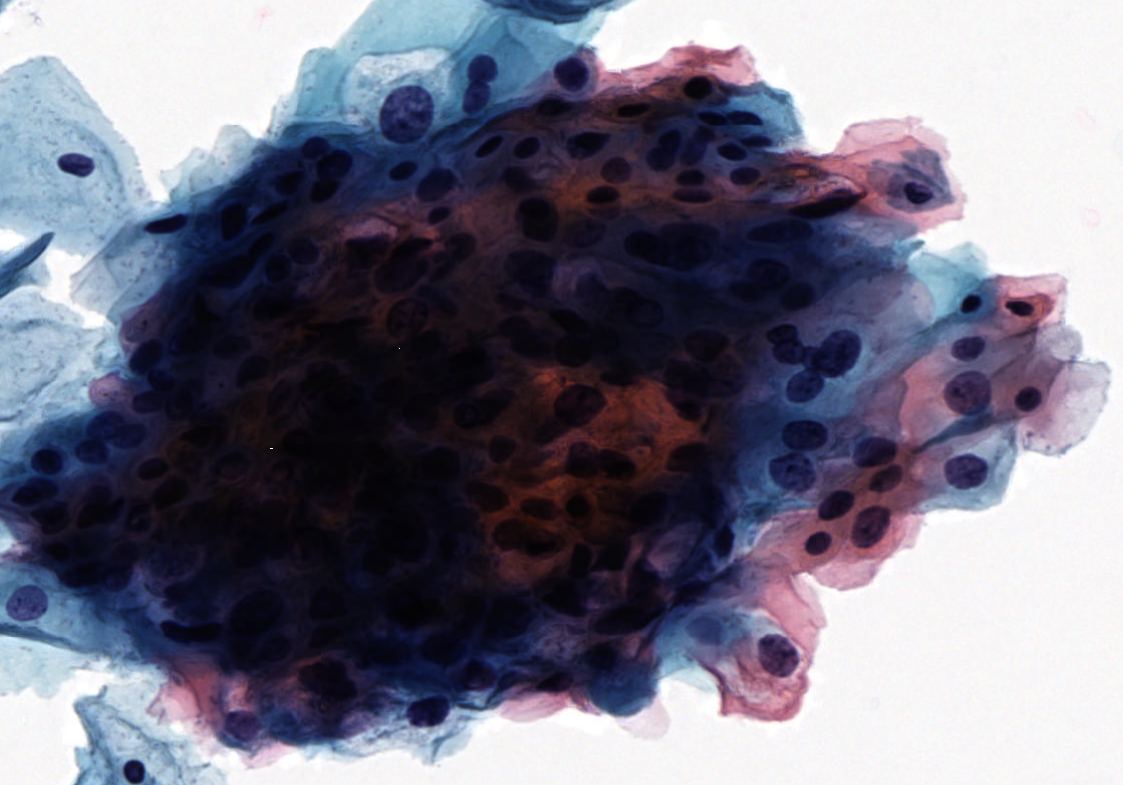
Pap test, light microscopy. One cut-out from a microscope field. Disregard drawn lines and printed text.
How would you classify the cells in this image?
The finding here is LSIL.